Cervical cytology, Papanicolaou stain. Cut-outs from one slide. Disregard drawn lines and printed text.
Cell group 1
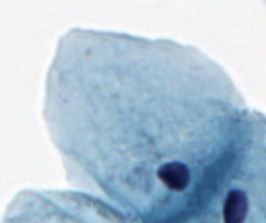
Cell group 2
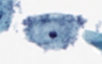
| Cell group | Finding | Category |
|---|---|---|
| 1 | intermediate squamous cell(s) | normal cellular component |
| 2 | Gardnerella vaginalis (shift in flora suggestive of bacterial vaginosis) | organism |